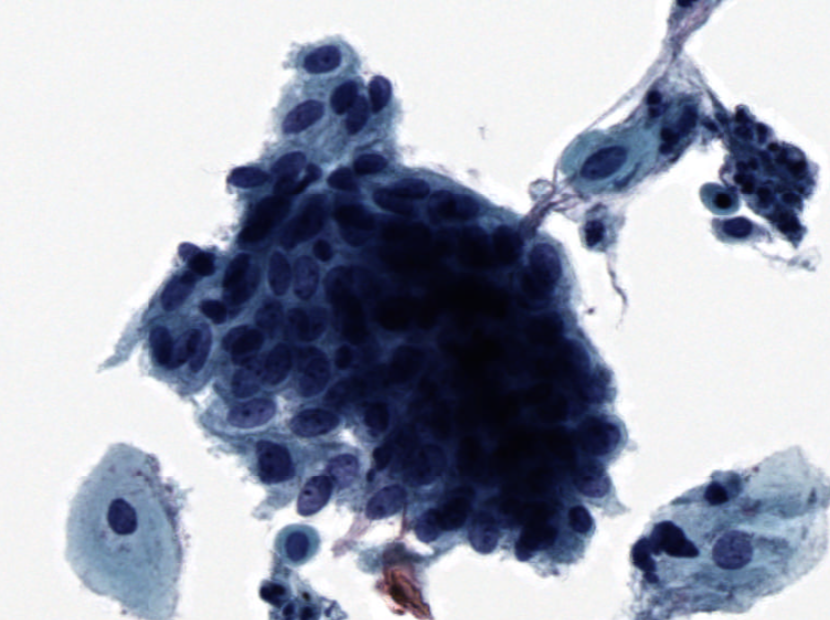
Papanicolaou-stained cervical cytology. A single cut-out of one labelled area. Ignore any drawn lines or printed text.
Interpretation: endocervical glandular cell(s).